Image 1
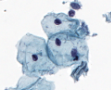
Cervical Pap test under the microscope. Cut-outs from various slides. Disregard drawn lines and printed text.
Superficial squamous cell(s).
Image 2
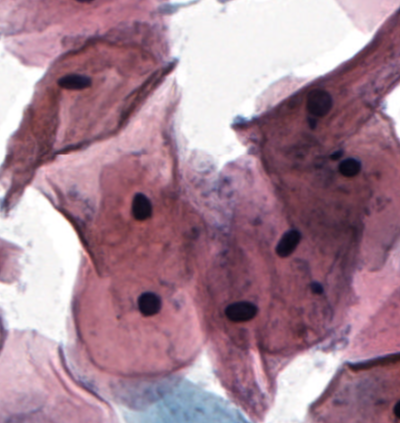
Interpretation: superficial squamous cell(s).
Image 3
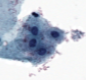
Seen here: squamous metaplasia (category: non-neoplastic finding).
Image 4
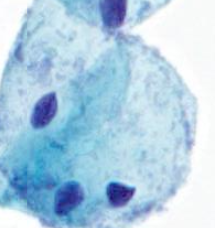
Shift in flora suggestive of bacterial vaginosis. Category: organism.
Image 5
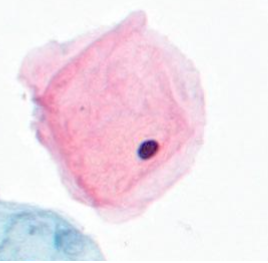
Seen here: superficial squamous cell(s) (category: normal cellular component).
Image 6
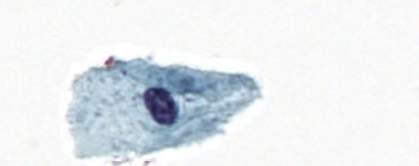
This shows intermediate squamous cell(s).